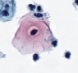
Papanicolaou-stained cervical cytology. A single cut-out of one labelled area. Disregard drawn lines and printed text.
This shows squamous cell(s) with a perinuclear halo.